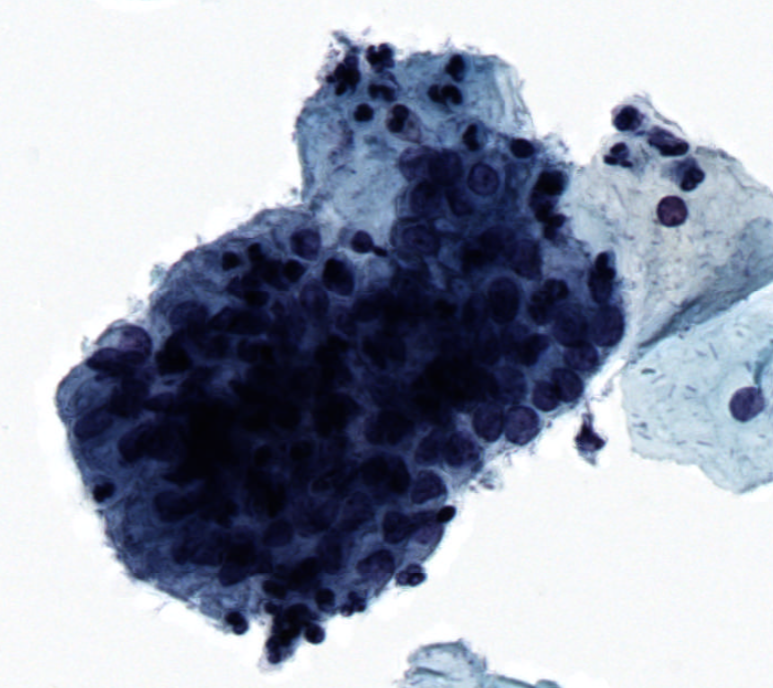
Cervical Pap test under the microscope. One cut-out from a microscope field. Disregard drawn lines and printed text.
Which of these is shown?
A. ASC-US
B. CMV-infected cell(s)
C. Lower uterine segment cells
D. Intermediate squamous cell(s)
A. ASC-US